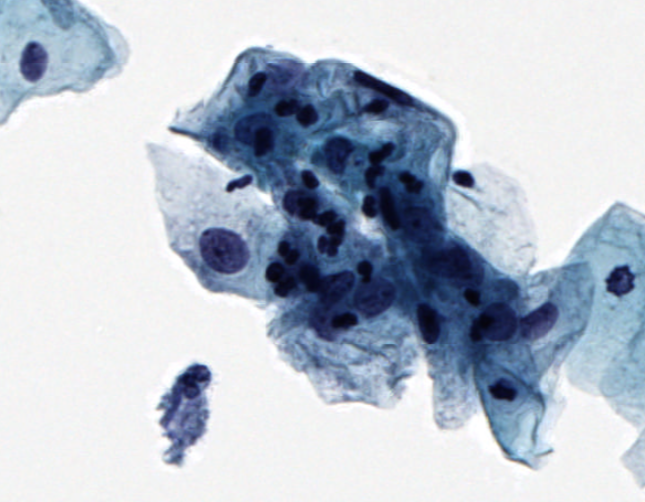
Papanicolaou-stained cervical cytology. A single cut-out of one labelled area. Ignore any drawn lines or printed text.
Intermediate squamous cell(s).